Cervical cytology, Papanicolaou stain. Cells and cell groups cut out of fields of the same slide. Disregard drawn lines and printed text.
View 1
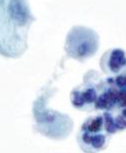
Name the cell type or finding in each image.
Trichomonas vaginalis. Category: organism.
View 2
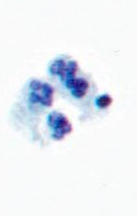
Read as neutrophil(s).
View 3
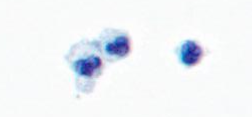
The finding here is neutrophil(s).
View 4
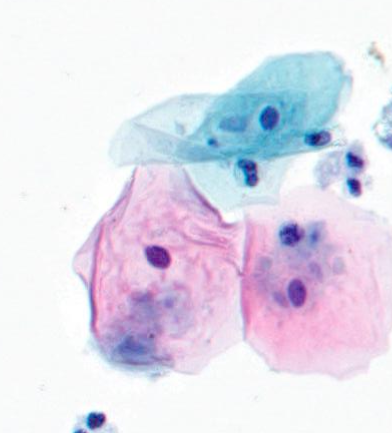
The finding here is superficial squamous cell(s).